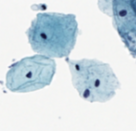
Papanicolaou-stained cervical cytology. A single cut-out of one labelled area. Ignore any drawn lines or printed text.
Interpretation: superficial squamous cell(s).